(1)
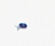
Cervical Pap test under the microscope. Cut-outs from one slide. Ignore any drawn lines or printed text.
Finding: polymorphonuclear neutrophil(s)
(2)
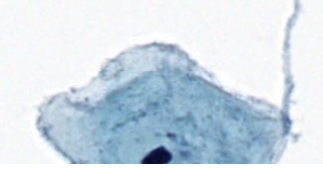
Finding: superficial squamous cell(s)
Category: normal cellular component
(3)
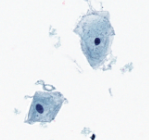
Finding: intermediate squamous cell(s)
Category: normal cellular component
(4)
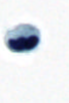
Finding: polymorphonuclear neutrophil(s)
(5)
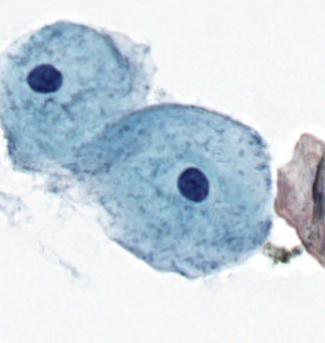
Finding: intermediate squamous cell(s)
Category: normal cellular component
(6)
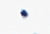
Finding: polymorphonuclear neutrophil(s)
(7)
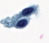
Finding: squamous metaplasia
Category: non-neoplastic finding
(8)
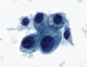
Finding: HSIL
Category: epithelial cell abnormality, squamous